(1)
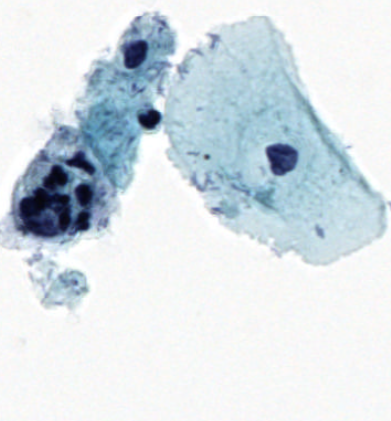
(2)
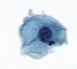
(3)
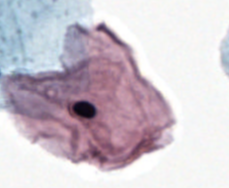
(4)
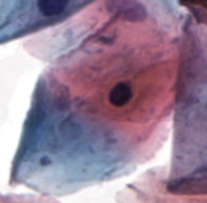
Pap test, light microscopy.
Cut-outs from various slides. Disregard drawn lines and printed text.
Image 1: intermediate squamous cell(s)
Image 2: ASC-US
Image 3: superficial squamous cell(s)
Image 4: superficial squamous cell(s)